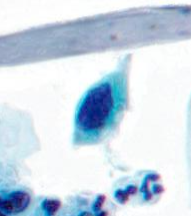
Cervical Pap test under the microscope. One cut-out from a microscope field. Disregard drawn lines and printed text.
{"finding": "LSIL", "category": "epithelial cell abnormality, squamous"}